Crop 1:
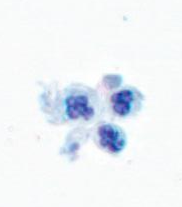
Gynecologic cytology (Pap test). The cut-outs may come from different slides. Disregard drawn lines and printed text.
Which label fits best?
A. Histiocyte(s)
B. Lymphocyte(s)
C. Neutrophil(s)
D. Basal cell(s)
C. Neutrophil(s)
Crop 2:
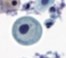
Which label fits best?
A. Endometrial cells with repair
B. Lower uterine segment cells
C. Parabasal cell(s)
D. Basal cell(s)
C. Parabasal cell(s)
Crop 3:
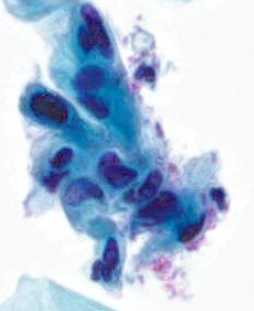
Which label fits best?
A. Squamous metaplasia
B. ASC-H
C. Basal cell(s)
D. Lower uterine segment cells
B. ASC-H